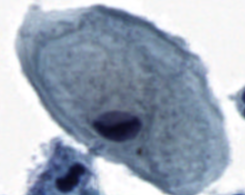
Pap test, light microscopy.
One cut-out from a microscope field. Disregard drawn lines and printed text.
{"finding": "superficial squamous cell(s)", "category": "normal cellular component"}